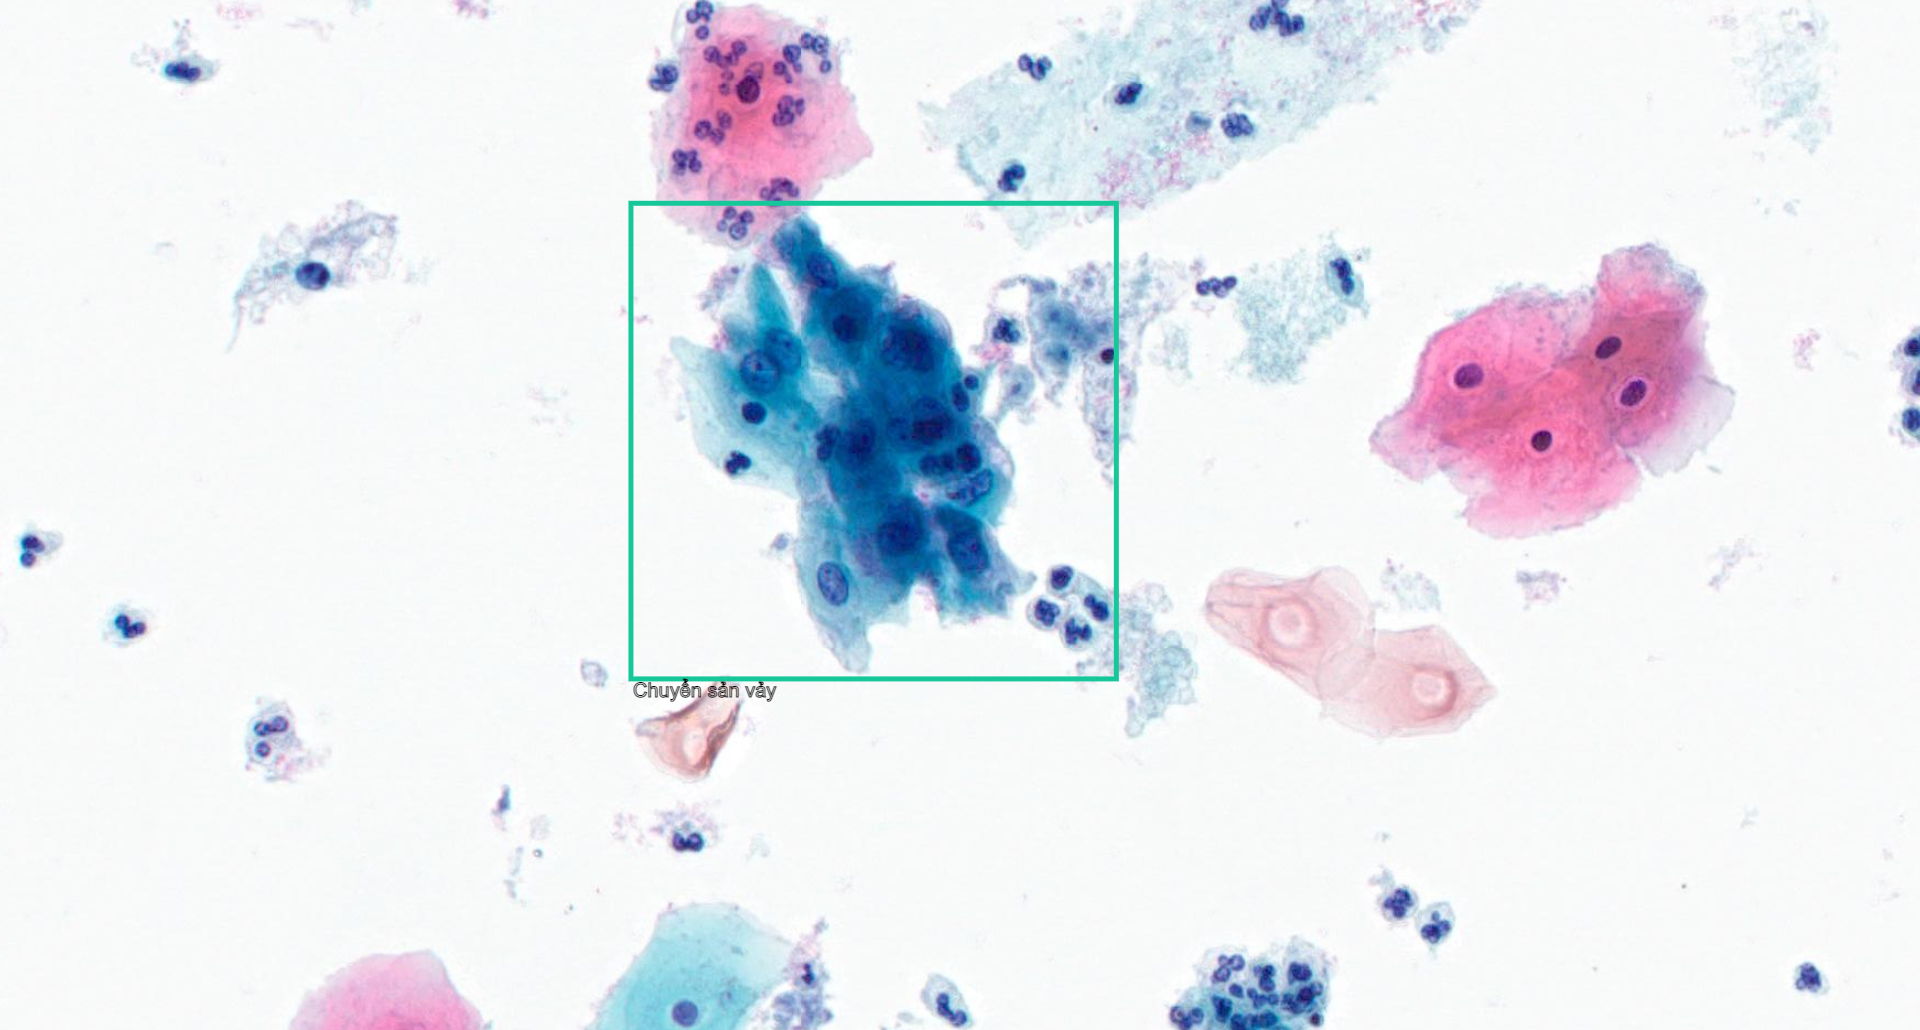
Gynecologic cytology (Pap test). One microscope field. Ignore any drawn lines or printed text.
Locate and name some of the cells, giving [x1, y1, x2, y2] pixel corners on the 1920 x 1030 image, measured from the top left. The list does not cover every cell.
Squamous metaplasia at [631, 203, 1116, 679]
Keratotic change at [1201, 545, 1395, 713]